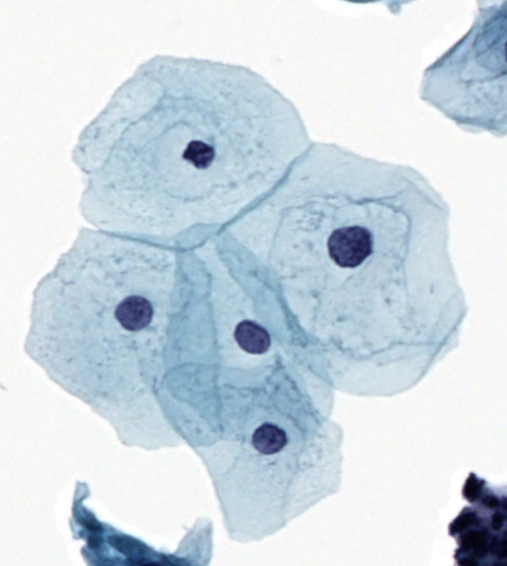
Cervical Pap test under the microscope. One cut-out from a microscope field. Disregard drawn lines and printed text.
Intermediate squamous cell(s). Category: normal cellular component.